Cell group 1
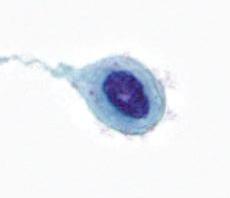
Cervical cytology, Papanicolaou stain.
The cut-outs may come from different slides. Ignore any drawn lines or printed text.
The finding here is high-grade squamous intraepithelial lesion (HSIL).
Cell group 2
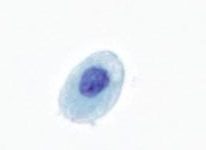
Interpretation: parabasal cell(s).
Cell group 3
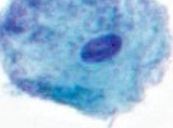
Read as Gardnerella vaginalis.
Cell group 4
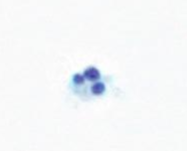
The finding here is neutrophil(s).
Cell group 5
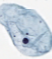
Superficial squamous cell(s).